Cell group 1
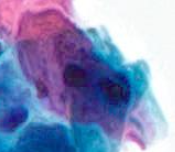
Cervical Pap test under the microscope.
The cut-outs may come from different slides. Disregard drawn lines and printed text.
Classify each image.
Superficial squamous cell(s).
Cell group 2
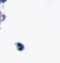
Neutrophil(s).